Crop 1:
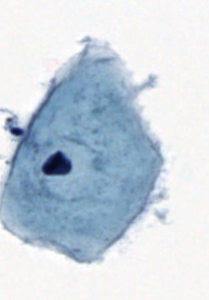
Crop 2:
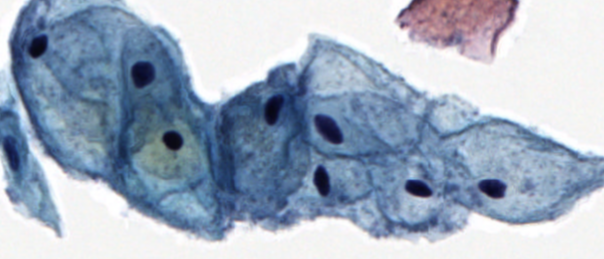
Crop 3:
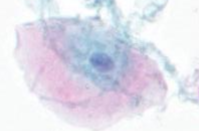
Cervical cytology, Papanicolaou stain.
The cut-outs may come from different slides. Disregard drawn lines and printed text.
{"crop_1": "intermediate squamous cell(s)", "crop_2": "superficial squamous cell(s)", "crop_3": "superficial squamous cell(s)"}